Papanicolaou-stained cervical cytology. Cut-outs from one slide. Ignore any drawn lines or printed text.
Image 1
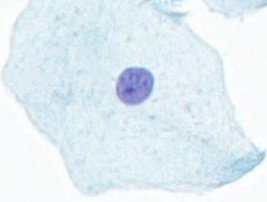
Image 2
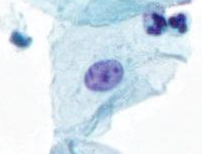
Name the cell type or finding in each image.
Image 1: intermediate squamous cell(s)
Image 2: intermediate squamous cell(s)